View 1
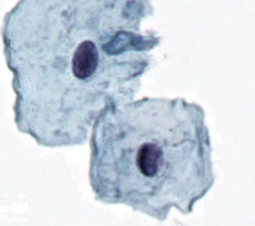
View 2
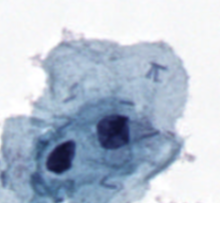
Pap test, light microscopy.
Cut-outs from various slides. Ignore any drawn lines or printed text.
View 1: intermediate squamous cell(s)
View 2: intermediate squamous cell(s)